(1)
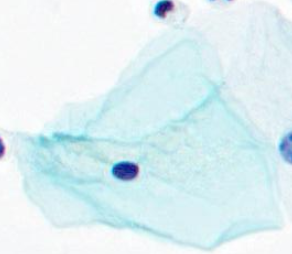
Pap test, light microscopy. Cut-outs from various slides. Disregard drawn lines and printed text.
Finding: superficial squamous cell(s)
Category: normal cellular component
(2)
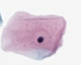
Finding: superficial squamous cell(s)
Category: normal cellular component
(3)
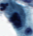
Finding: squamous cell(s) with repair
Category: non-neoplastic finding
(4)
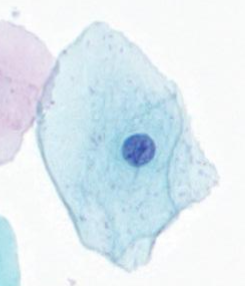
Finding: intermediate squamous cell(s)
Category: normal cellular component
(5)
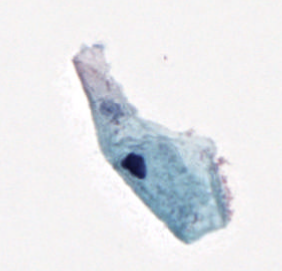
Finding: intermediate squamous cell(s)
Category: normal cellular component